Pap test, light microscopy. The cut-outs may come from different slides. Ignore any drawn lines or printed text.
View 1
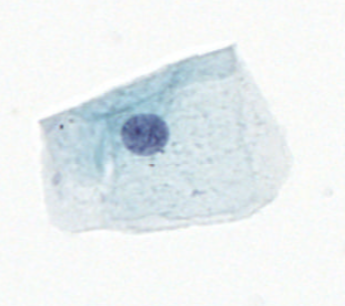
This shows intermediate squamous cell(s).
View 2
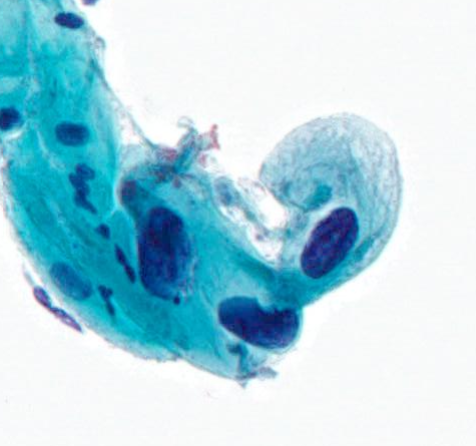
Read as LSIL.
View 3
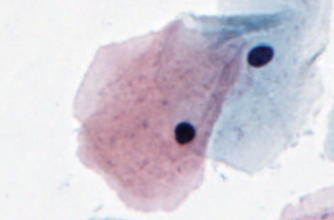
Read as superficial squamous cell(s).
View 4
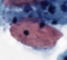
Superficial squamous cell(s). Category: normal cellular component.